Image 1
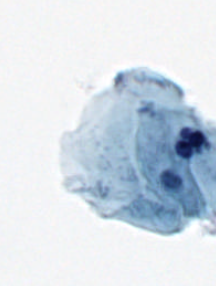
Gynecologic cytology (Pap test).
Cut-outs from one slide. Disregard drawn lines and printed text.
Finding: intermediate squamous cell(s)
Category: normal cellular component
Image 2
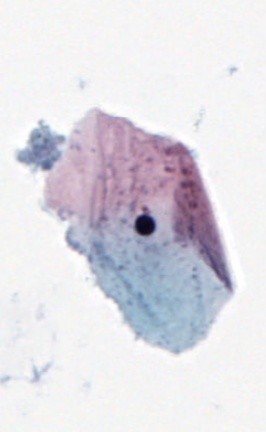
Finding: superficial squamous cell(s)
Category: normal cellular component
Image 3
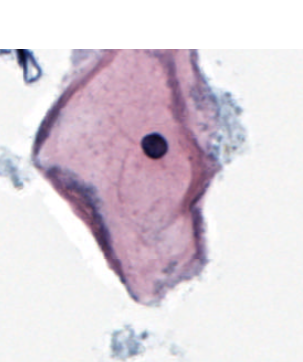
Finding: superficial squamous cell(s)
Category: normal cellular component
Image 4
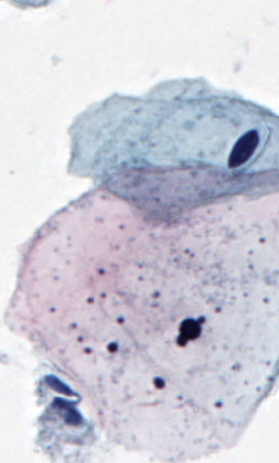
Finding: superficial squamous cell(s)
Category: normal cellular component
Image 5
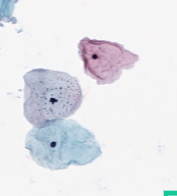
Finding: superficial squamous cell(s)
Category: normal cellular component
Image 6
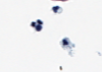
Finding: neutrophil(s)
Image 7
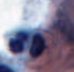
Finding: neutrophil(s)
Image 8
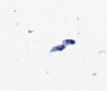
Finding: neutrophil(s)